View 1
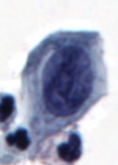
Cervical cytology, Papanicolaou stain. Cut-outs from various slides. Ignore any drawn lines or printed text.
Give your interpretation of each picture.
The finding here is HSIL.
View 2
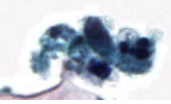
The finding here is neutrophil(s).
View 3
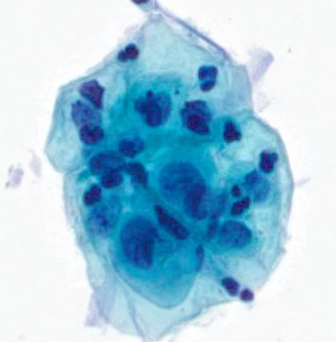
The finding here is LSIL.
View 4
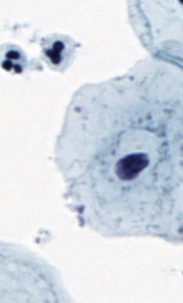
Read as intermediate squamous cell(s).
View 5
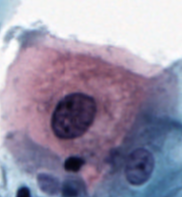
Atypical squamous cells of undetermined significance (ASC-US).
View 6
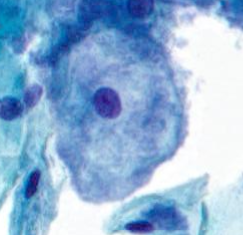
The finding here is shift in flora suggestive of bacterial vaginosis.